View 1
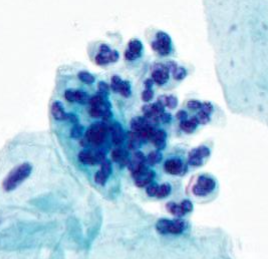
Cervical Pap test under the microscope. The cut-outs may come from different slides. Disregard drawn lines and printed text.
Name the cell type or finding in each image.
The finding here is neutrophil(s).
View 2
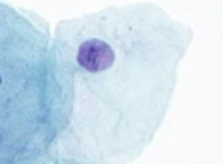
The finding here is intermediate squamous cell(s).
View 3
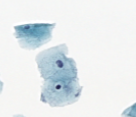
Superficial squamous cell(s). Category: normal cellular component.
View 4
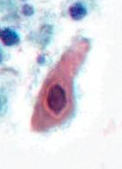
Read as LSIL.
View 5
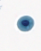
The finding here is parabasal cell(s).
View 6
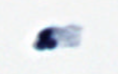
The finding here is neutrophil(s).